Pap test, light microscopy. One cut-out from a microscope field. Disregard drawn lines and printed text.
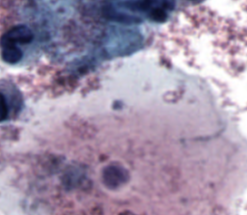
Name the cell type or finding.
This shows Gardnerella vaginalis (shift in flora suggestive of bacterial vaginosis).